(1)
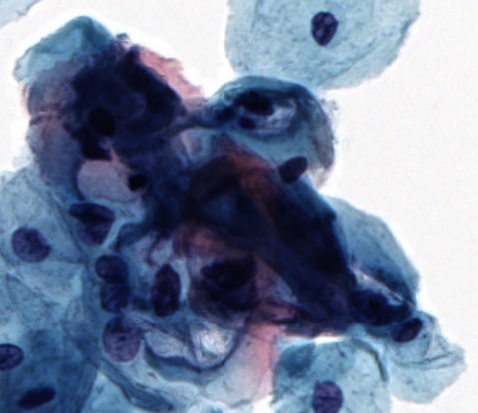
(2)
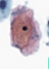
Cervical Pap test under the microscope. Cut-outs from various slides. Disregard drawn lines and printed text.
Image 1: LSIL
Image 2: superficial squamous cell(s)